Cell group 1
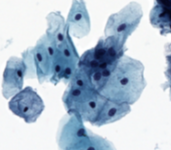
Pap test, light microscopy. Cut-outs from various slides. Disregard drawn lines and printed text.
Finding: intermediate squamous cell(s)
Category: normal cellular component
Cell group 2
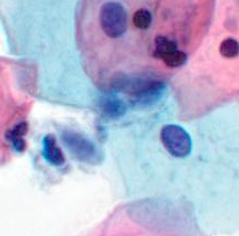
Finding: Trichomonas vaginalis
Category: organism
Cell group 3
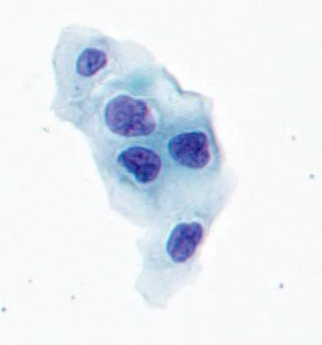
Finding: LSIL
Category: epithelial cell abnormality, squamous